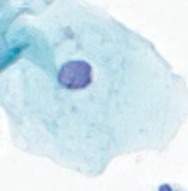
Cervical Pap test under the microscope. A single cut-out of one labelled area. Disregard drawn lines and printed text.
{"finding": "intermediate squamous cell(s)", "category": "normal cellular component"}